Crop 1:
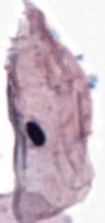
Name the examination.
Cervical cytology, Papanicolaou stain.
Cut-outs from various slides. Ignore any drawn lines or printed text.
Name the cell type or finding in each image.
Seen here: superficial squamous cell(s) (category: normal cellular component).
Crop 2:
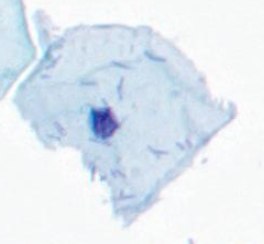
Seen here: intermediate squamous cell(s) (category: normal cellular component).
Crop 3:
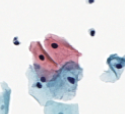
This shows superficial squamous cell(s).
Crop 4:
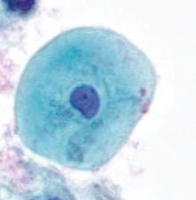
Read as squamous metaplasia.
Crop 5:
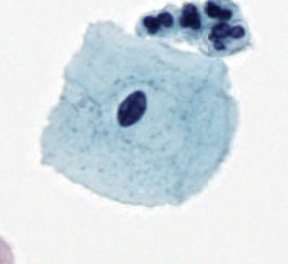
Interpretation: intermediate squamous cell(s).